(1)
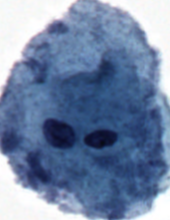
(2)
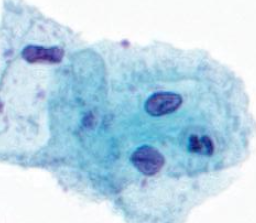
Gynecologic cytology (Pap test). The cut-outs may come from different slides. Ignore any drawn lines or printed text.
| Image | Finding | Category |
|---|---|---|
| 1 | Gardnerella vaginalis (shift in flora suggestive of bacterial vaginosis) | organism |
| 2 | Gardnerella vaginalis (shift in flora suggestive of bacterial vaginosis) | organism |